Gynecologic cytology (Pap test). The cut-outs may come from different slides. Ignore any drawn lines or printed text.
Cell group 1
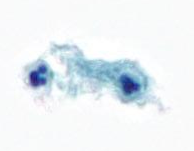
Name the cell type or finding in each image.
Polymorphonuclear neutrophil(s).
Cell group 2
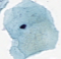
This shows superficial squamous cell(s).